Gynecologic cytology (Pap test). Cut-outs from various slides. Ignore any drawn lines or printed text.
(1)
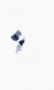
The finding here is polymorphonuclear neutrophil(s).
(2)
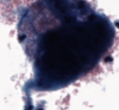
Cellular changes consistent with herpes simplex virus.
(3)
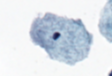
Gardnerella vaginalis (shift in flora suggestive of bacterial vaginosis). Category: organism.
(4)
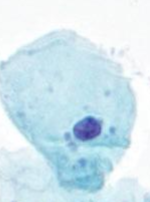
Read as intermediate squamous cell(s).
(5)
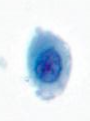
Squamous metaplasia. Category: non-neoplastic finding.
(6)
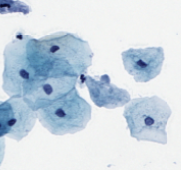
The finding here is intermediate squamous cell(s).